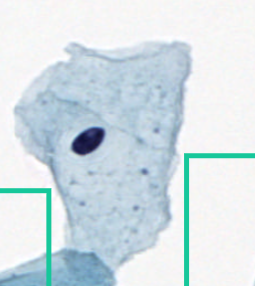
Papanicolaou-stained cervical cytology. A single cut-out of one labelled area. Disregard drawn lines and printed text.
Finding: intermediate squamous cell(s)
Category: normal cellular component